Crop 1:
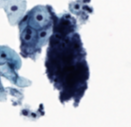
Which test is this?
Cervical cytology, Papanicolaou stain.
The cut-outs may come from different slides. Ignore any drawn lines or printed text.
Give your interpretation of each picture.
Interpretation: shift in flora suggestive of bacterial vaginosis.
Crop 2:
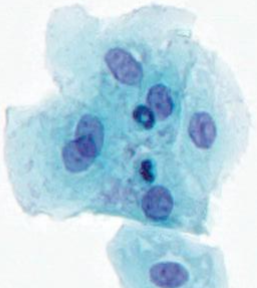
Intermediate squamous cell(s).
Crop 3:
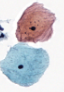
Seen here: superficial squamous cell(s) (category: normal cellular component).
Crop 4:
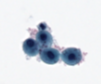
Parabasal cell(s). Category: normal cellular component.
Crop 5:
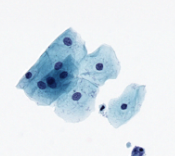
Intermediate squamous cell(s).
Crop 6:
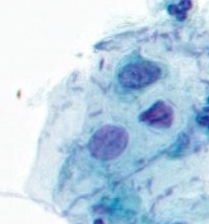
Interpretation: intermediate squamous cell(s).